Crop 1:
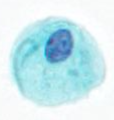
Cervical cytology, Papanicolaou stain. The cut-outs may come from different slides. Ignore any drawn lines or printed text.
{"finding": "intermediate squamous cell(s)", "category": "normal cellular component"}
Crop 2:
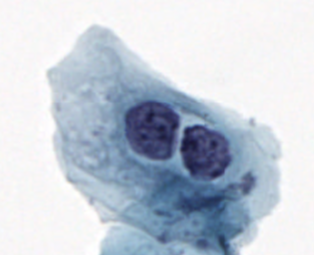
{"finding": "LSIL", "category": "epithelial cell abnormality, squamous"}
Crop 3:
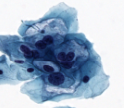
{"finding": "LSIL", "category": "epithelial cell abnormality, squamous"}
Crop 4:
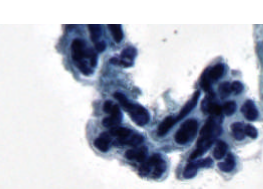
{"finding": "neutrophil(s)"}
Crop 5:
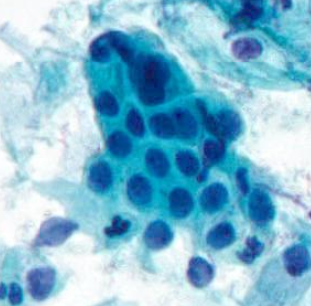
{"finding": "squamous metaplasia", "category": "non-neoplastic finding"}
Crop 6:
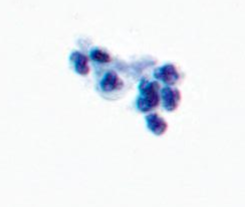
{"finding": "neutrophil(s)"}